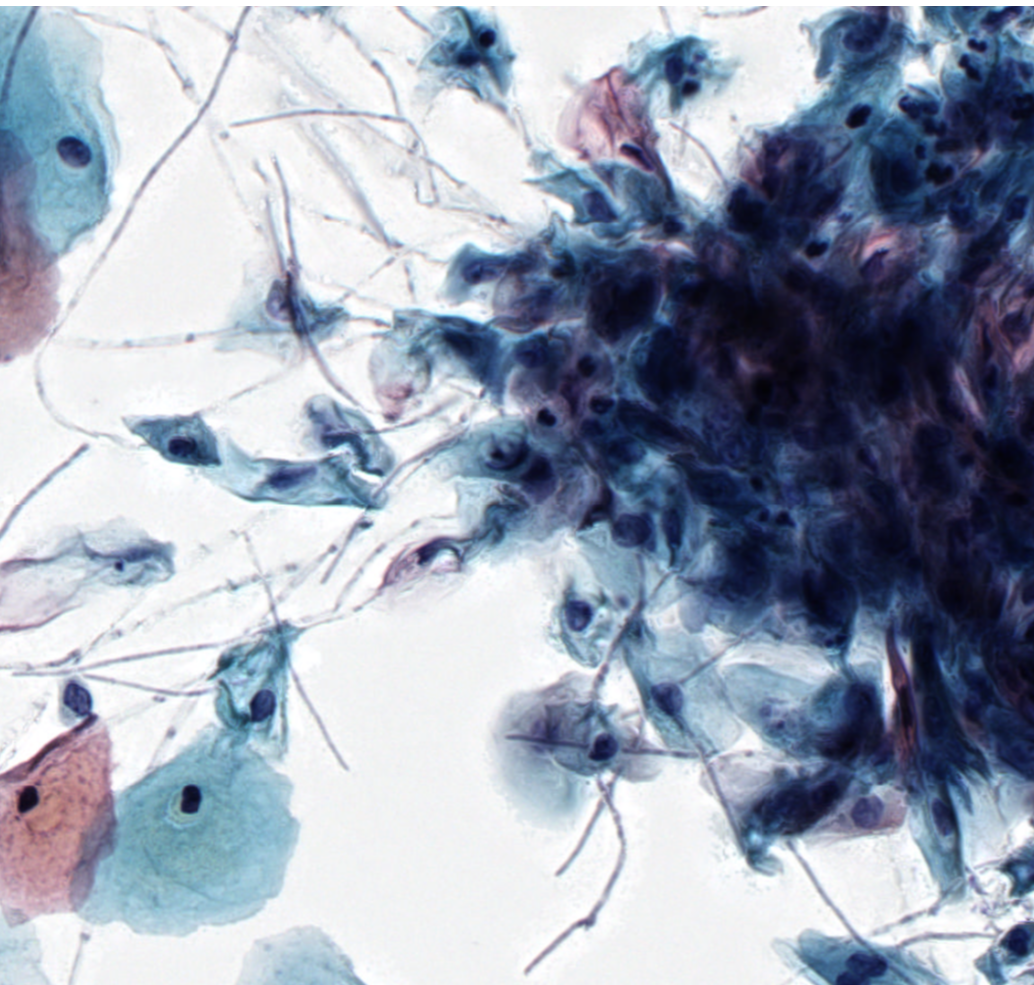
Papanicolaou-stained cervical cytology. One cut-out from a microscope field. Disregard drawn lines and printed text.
This shows Candida spp.